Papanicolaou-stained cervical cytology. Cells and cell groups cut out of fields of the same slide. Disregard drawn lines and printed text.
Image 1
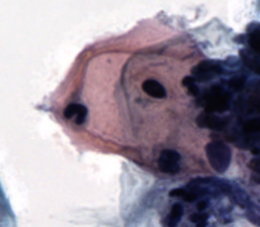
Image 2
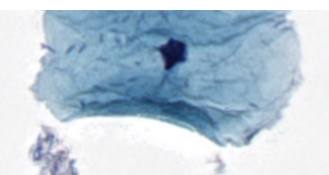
{"image_1": "superficial squamous cell(s)", "image_2": "intermediate squamous cell(s)"}